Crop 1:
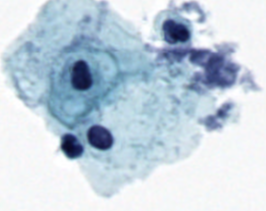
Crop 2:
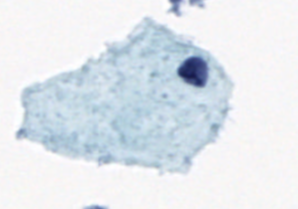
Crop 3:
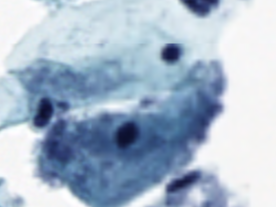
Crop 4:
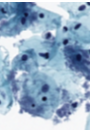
Papanicolaou-stained cervical cytology.
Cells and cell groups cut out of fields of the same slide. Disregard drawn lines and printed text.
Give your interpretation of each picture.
Crop 1: superficial squamous cell(s)
Crop 2: intermediate squamous cell(s)
Crop 3: Gardnerella vaginalis
Crop 4: Gardnerella vaginalis